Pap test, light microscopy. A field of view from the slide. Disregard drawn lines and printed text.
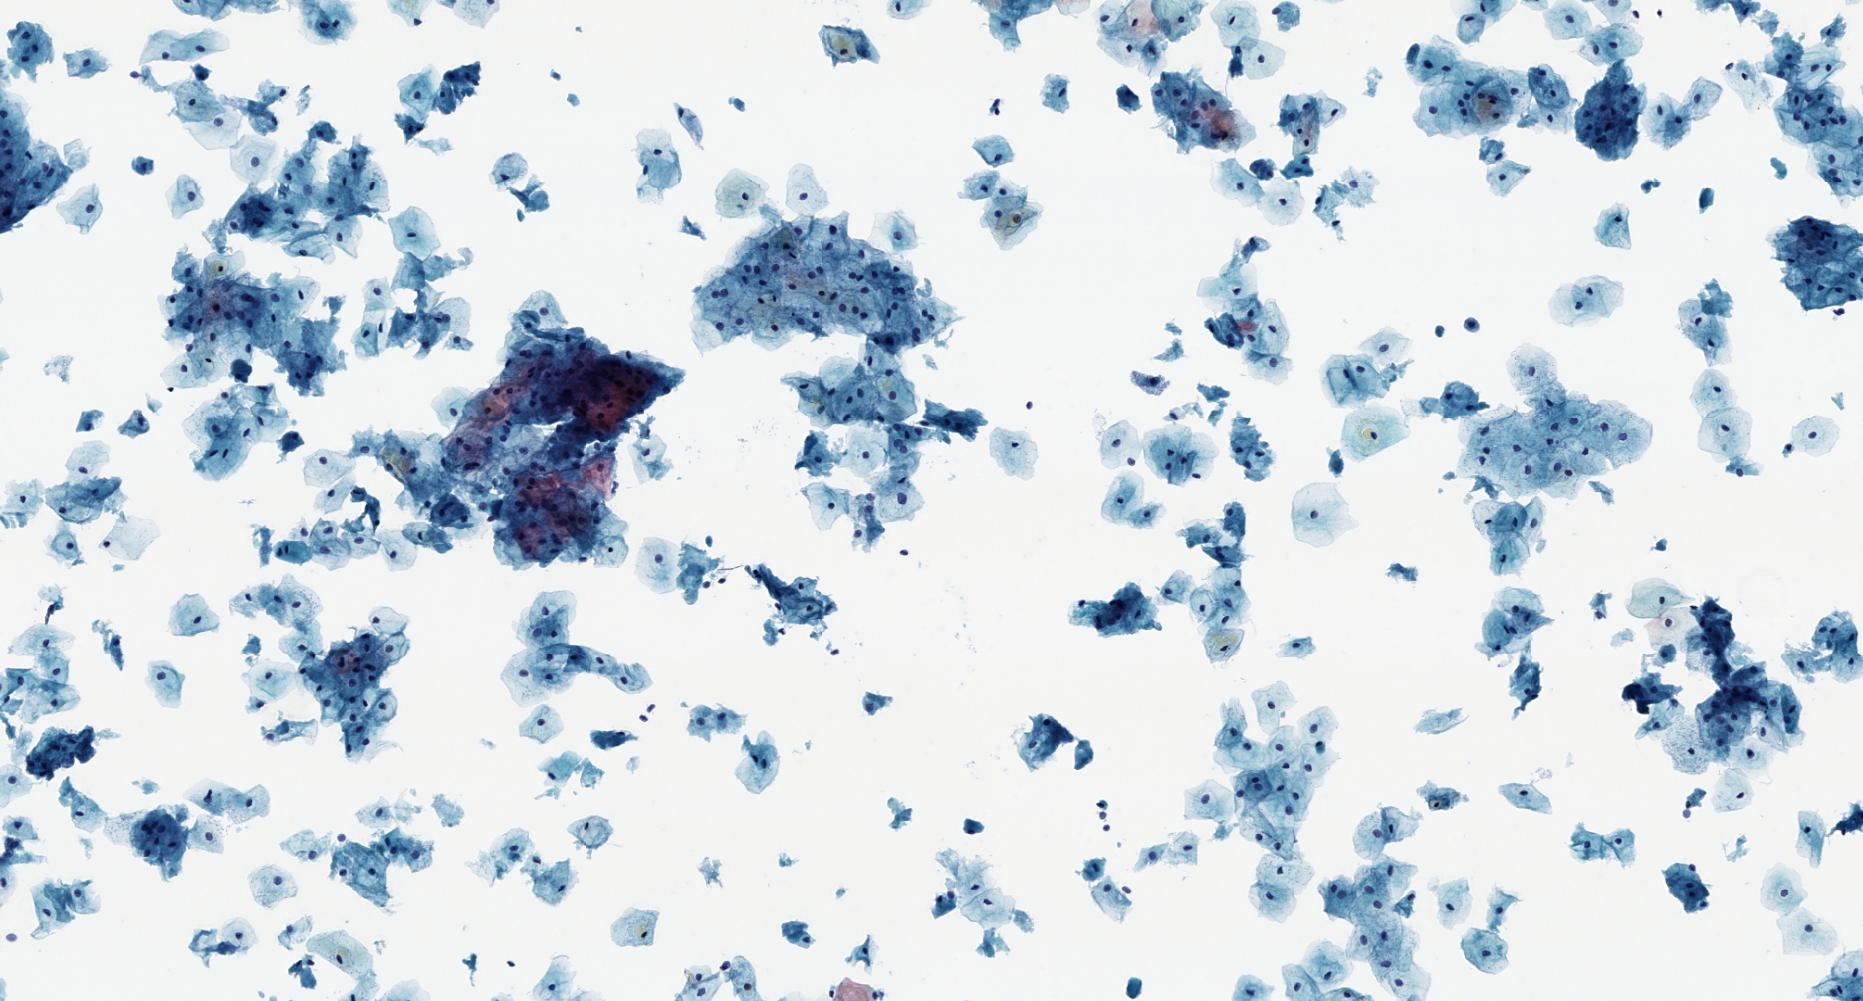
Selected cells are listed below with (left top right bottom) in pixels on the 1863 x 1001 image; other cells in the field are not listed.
- (151 578 237 657): superficial squamous cell(s)
- (1185 660 1351 917): intermediate squamous cell(s)
- (1523 253 1651 343): superficial squamous cell(s)